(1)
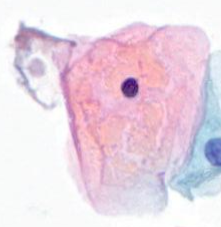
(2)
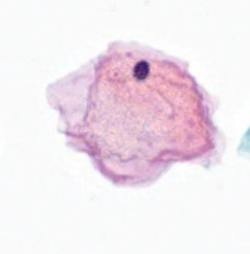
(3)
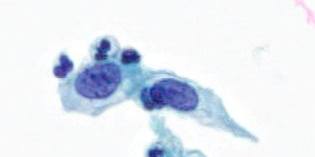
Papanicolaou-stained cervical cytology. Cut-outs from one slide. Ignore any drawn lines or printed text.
{"image_1": "superficial squamous cell(s)", "image_2": "superficial squamous cell(s)", "image_3": "HSIL"}